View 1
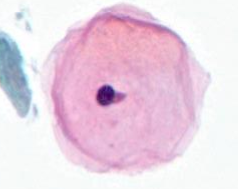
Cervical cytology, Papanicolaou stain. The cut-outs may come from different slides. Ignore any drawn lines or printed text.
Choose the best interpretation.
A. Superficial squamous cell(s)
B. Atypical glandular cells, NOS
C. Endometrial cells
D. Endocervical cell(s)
A. Superficial squamous cell(s)
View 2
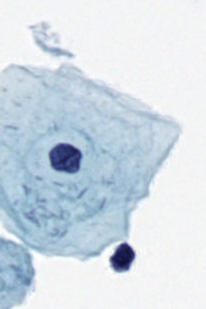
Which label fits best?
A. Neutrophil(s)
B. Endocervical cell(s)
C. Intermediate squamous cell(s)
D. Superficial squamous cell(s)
C. Intermediate squamous cell(s)